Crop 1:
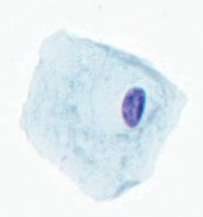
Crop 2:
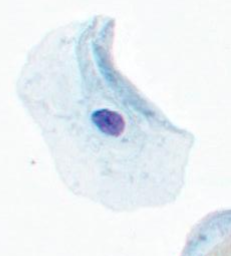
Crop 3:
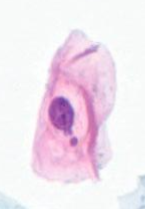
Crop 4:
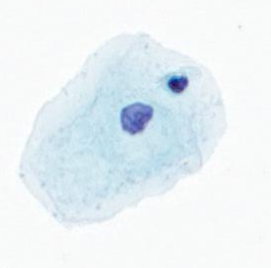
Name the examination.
Pap test, light microscopy.
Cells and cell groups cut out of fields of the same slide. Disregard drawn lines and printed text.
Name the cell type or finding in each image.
Crop 1: intermediate squamous cell(s)
Crop 2: intermediate squamous cell(s)
Crop 3: ASC-US
Crop 4: intermediate squamous cell(s)